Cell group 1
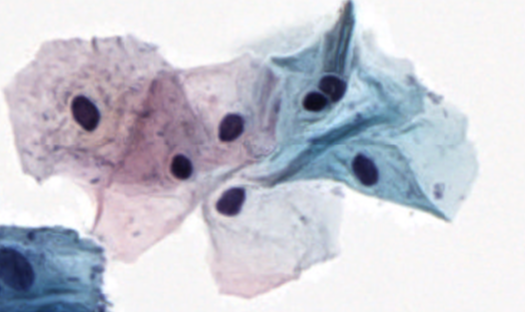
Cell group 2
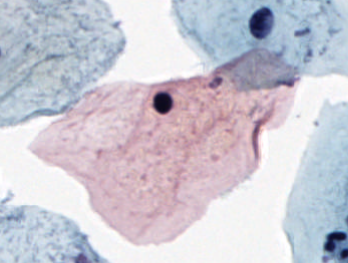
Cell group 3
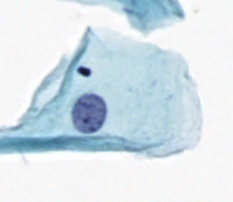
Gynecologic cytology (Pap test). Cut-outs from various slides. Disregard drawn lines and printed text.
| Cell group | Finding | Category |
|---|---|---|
| 1 | superficial squamous cell(s) | normal cellular component |
| 2 | superficial squamous cell(s) | normal cellular component |
| 3 | intermediate squamous cell(s) | normal cellular component |